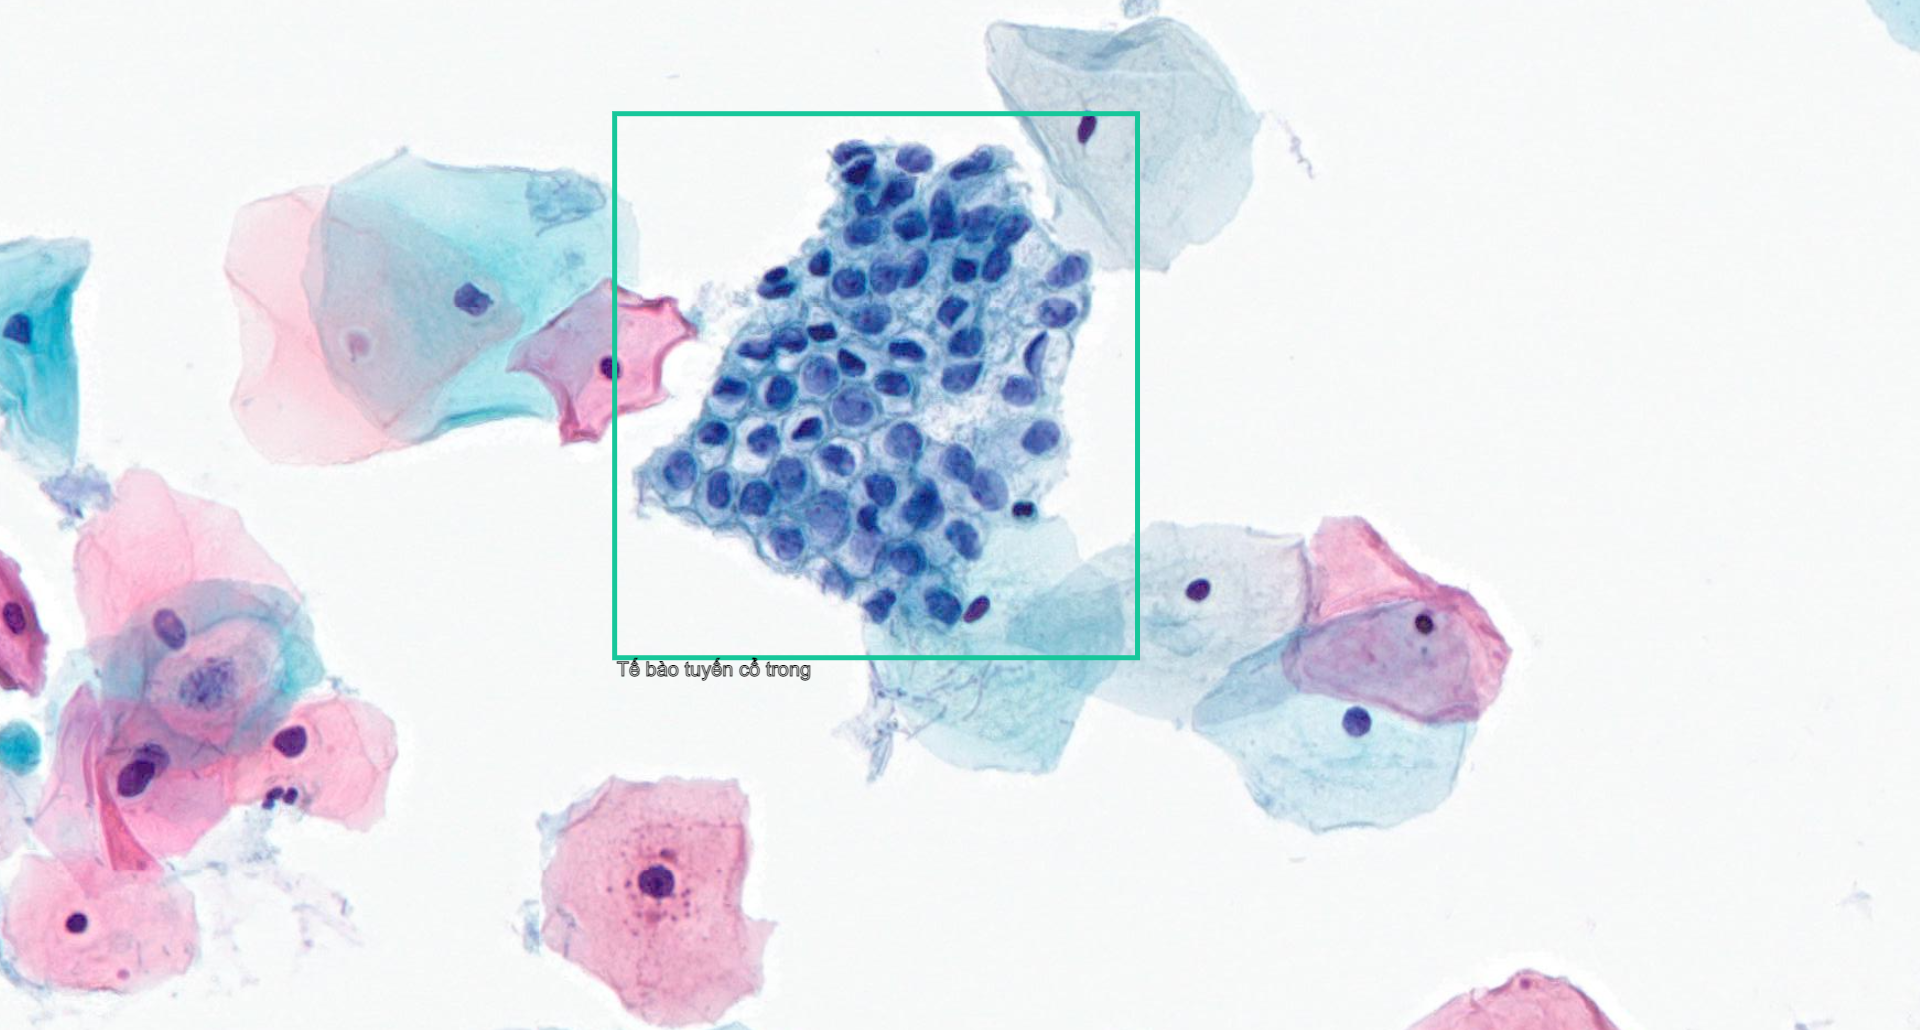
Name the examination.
Papanicolaou-stained cervical cytology.
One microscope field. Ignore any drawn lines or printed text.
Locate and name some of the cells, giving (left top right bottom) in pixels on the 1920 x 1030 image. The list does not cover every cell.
Atypical squamous cells of undetermined significance (ASC-US) at (124 593 310 768)
Endocervical cell(s) at (615 114 1138 658)